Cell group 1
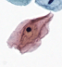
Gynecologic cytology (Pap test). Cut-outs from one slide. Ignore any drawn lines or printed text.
Finding: superficial squamous cell(s)
Category: normal cellular component
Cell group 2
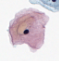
Finding: superficial squamous cell(s)
Category: normal cellular component
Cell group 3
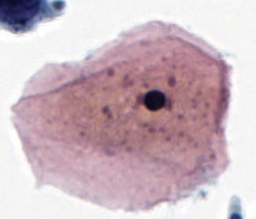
Finding: superficial squamous cell(s)
Category: normal cellular component
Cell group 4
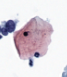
Finding: superficial squamous cell(s)
Category: normal cellular component